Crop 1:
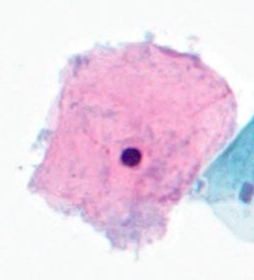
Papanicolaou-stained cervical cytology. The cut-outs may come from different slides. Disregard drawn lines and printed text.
This shows superficial squamous cell(s).
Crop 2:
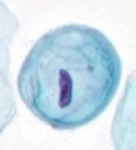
This shows intermediate squamous cell(s).
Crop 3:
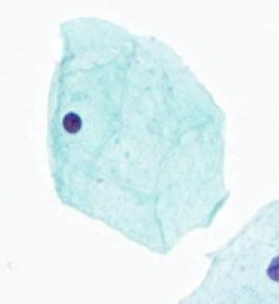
This shows superficial squamous cell(s).
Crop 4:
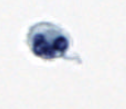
Polymorphonuclear neutrophil(s).
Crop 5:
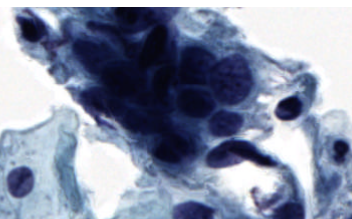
HSIL. Category: epithelial cell abnormality, squamous.
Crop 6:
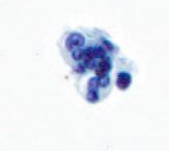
Polymorphonuclear neutrophil(s).
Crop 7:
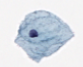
Intermediate squamous cell(s). Category: normal cellular component.
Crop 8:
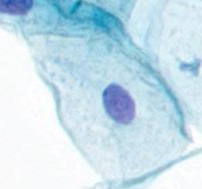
Intermediate squamous cell(s).